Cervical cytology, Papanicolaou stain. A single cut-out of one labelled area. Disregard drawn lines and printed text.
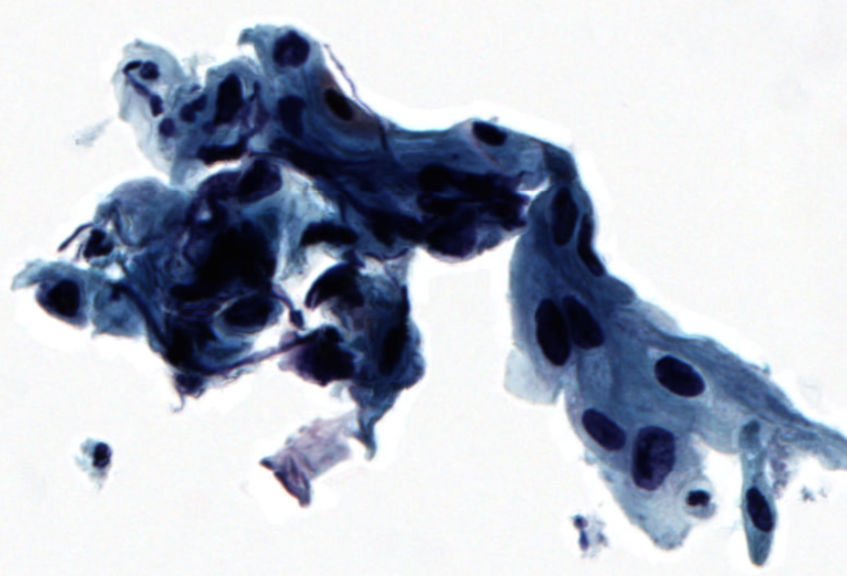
Finding: ASC-H
Category: epithelial cell abnormality, squamous